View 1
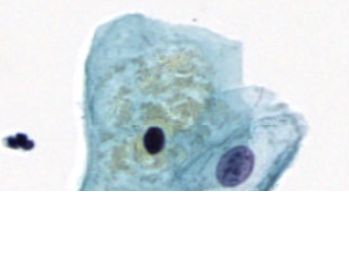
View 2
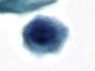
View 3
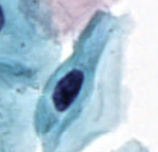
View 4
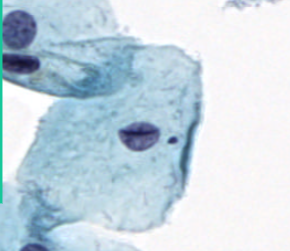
Gynecologic cytology (Pap test).
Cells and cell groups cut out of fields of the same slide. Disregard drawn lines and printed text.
{"view_1": "superficial squamous cell(s)", "view_2": "squamous metaplasia", "view_3": "ASC-US", "view_4": "intermediate squamous cell(s)"}